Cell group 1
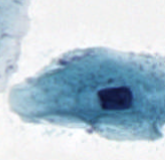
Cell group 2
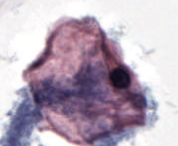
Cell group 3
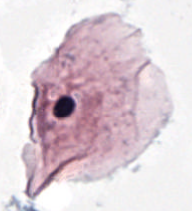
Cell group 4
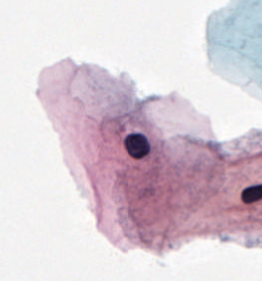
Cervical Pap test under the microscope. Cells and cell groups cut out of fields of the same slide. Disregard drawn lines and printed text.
Cell group 1: intermediate squamous cell(s)
Cell group 2: superficial squamous cell(s)
Cell group 3: superficial squamous cell(s)
Cell group 4: superficial squamous cell(s)